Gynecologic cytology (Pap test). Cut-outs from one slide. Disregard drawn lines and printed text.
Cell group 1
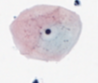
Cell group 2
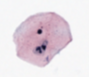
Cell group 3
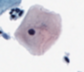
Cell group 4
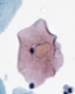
Cell group 1: superficial squamous cell(s)
Cell group 2: superficial squamous cell(s)
Cell group 3: superficial squamous cell(s)
Cell group 4: superficial squamous cell(s)